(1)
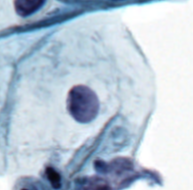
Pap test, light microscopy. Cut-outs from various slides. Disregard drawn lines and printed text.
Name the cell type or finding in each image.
The finding here is intermediate squamous cell(s).
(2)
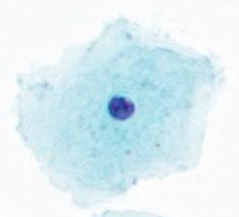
Seen here: intermediate squamous cell(s) (category: normal cellular component).